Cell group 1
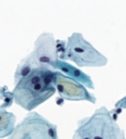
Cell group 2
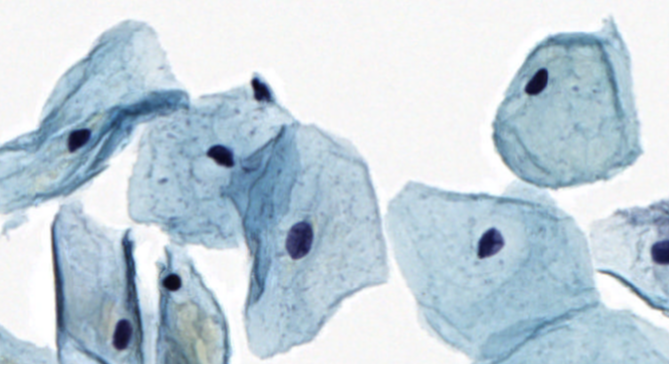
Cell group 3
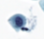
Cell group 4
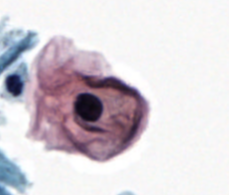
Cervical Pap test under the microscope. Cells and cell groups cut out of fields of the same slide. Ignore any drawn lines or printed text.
{"cell_group_1": "intermediate squamous cell(s)", "cell_group_2": "intermediate squamous cell(s)", "cell_group_3": "squamous metaplasia", "cell_group_4": "ASC-US"}